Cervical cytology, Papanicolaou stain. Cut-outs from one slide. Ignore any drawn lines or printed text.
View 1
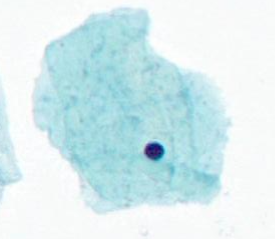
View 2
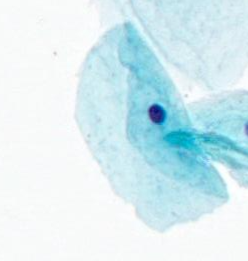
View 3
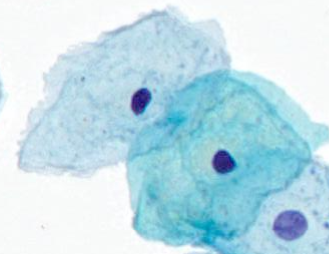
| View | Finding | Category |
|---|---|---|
| 1 | superficial squamous cell(s) | normal cellular component |
| 2 | superficial squamous cell(s) | normal cellular component |
| 3 | superficial squamous cell(s) | normal cellular component |